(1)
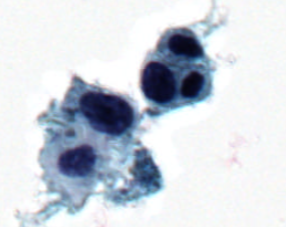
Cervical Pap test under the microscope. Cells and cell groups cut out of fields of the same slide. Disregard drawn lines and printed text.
The finding here is atypical glandular cells, favor neoplastic.
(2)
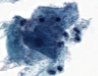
The finding here is Gardnerella vaginalis (shift in flora suggestive of bacterial vaginosis).
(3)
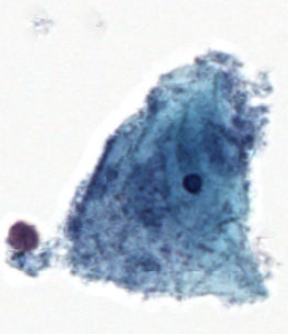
Gardnerella vaginalis (shift in flora suggestive of bacterial vaginosis). Category: organism.
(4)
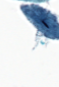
Gardnerella vaginalis (shift in flora suggestive of bacterial vaginosis).
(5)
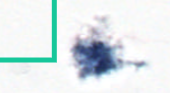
The finding here is polymorphonuclear neutrophil(s).